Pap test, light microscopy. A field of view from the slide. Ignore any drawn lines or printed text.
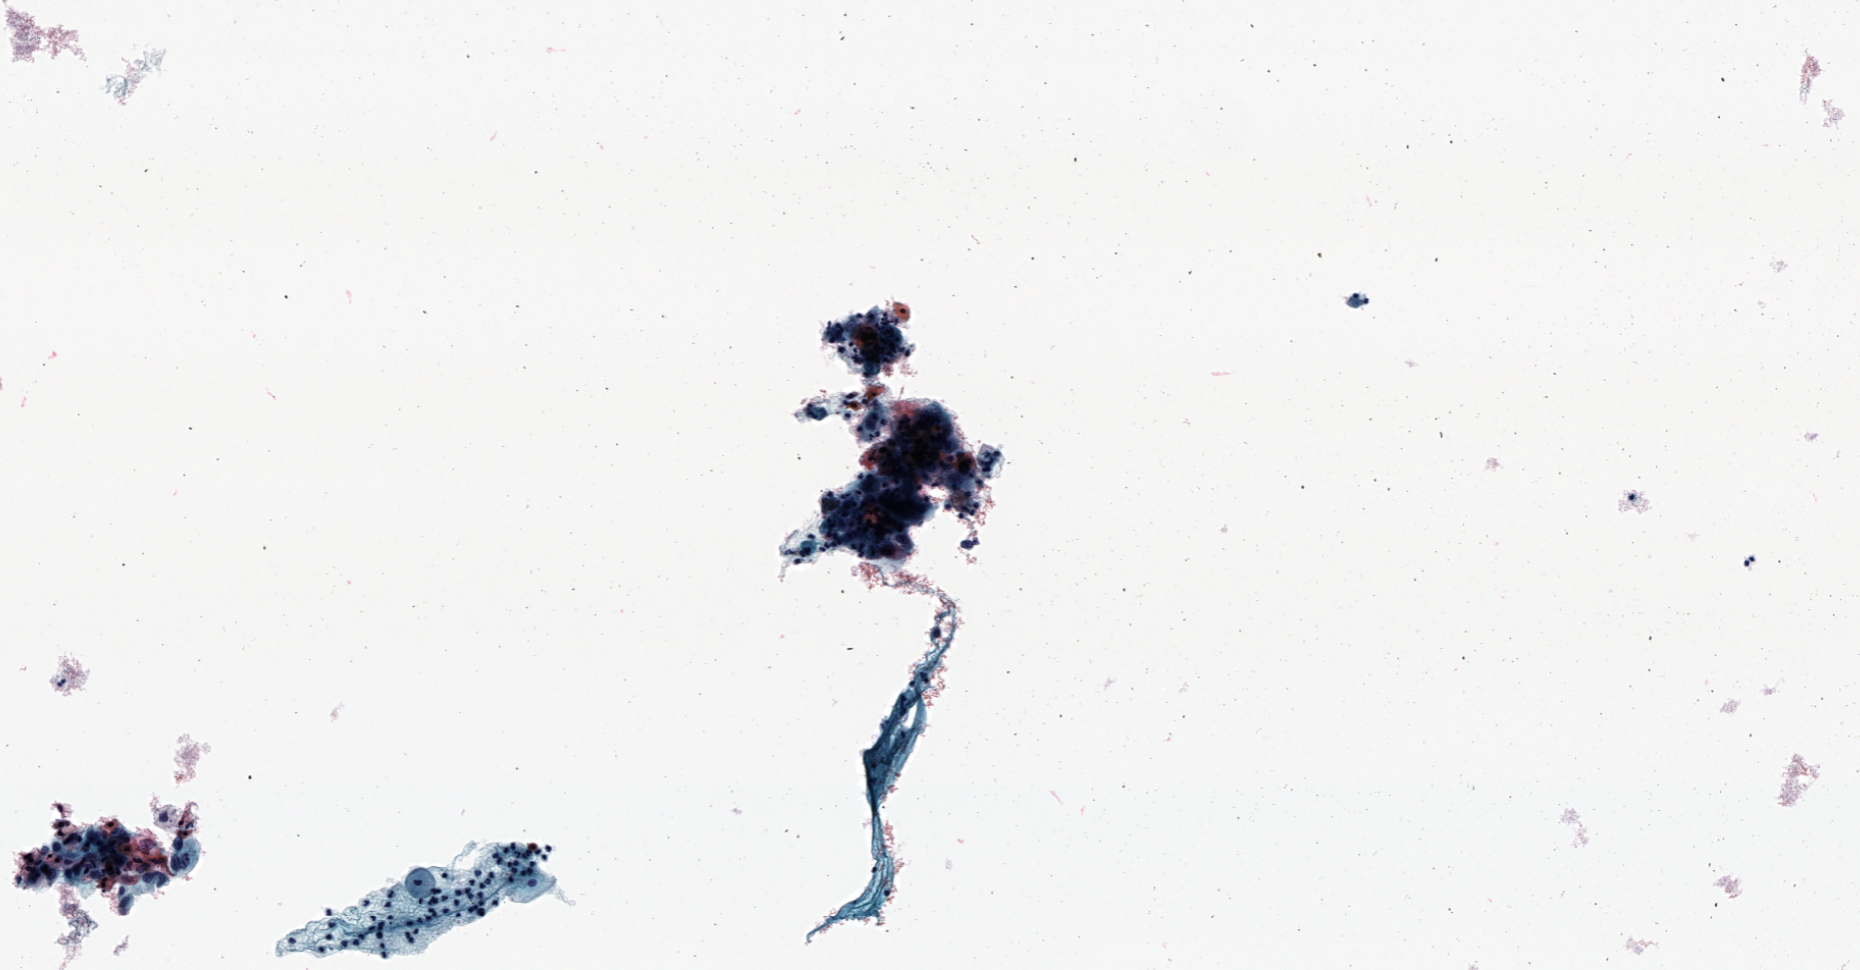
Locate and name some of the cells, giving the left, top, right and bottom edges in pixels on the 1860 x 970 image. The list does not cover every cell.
ASC-H at left=144, top=796, right=199, bottom=836
Parabasal cell(s) at left=366, top=823, right=499, bottom=945
Squamous metaplasia at left=1330, top=279, right=1376, bottom=315
Polymorphonuclear neutrophil(s) at left=1615, top=469, right=1660, bottom=530
Polymorphonuclear neutrophil(s) at left=1724, top=538, right=1772, bottom=580